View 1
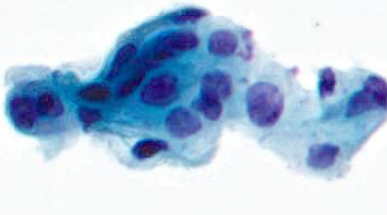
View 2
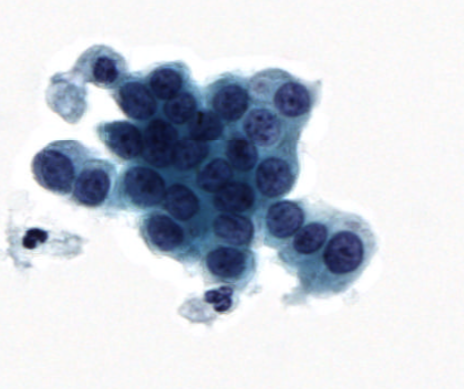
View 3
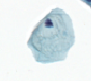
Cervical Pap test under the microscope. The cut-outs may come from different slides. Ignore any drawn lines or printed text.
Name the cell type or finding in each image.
View 1: squamous metaplasia
View 2: squamous metaplasia
View 3: intermediate squamous cell(s)